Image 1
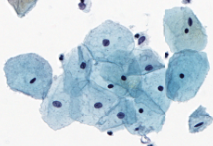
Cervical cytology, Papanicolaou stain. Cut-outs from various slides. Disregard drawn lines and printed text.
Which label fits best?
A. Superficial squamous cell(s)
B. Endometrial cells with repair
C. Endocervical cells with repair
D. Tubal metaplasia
A. Superficial squamous cell(s)
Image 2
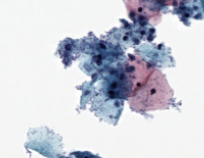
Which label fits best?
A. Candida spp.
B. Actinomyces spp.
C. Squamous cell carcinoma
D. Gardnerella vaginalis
D. Gardnerella vaginalis
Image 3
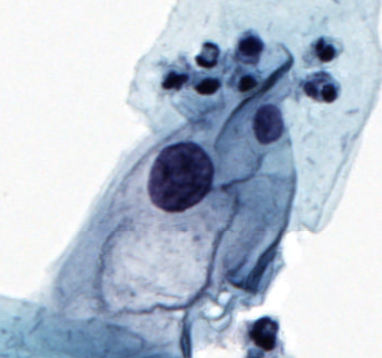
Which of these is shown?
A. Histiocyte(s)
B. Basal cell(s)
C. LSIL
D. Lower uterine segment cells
C. LSIL